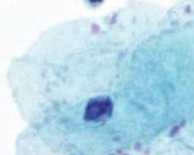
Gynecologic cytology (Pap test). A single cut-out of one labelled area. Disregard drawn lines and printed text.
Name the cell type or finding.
Interpretation: superficial squamous cell(s).